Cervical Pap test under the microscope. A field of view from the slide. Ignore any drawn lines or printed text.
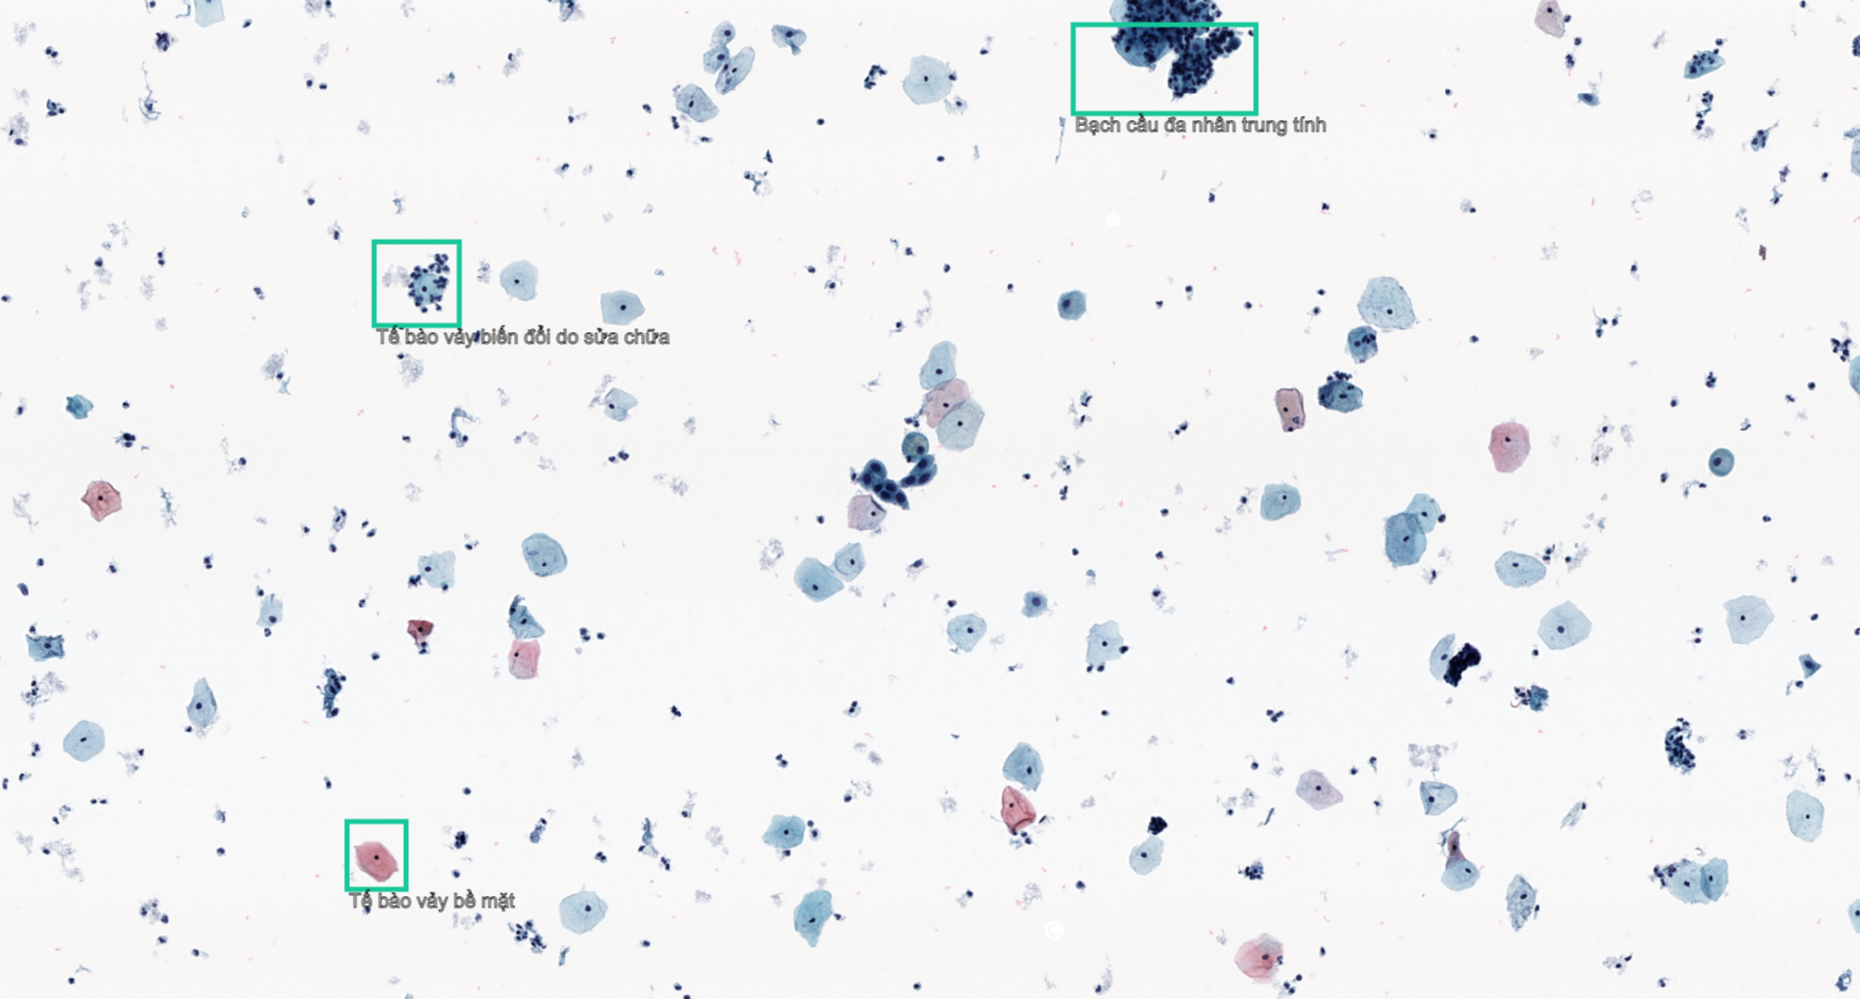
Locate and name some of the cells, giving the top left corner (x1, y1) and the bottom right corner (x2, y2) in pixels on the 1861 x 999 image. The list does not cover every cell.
1. Superficial squamous cell(s): x1=348, y1=822, x2=407, y2=890
2. Neutrophil(s): x1=1074, y1=25, x2=1256, y2=114